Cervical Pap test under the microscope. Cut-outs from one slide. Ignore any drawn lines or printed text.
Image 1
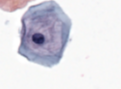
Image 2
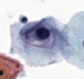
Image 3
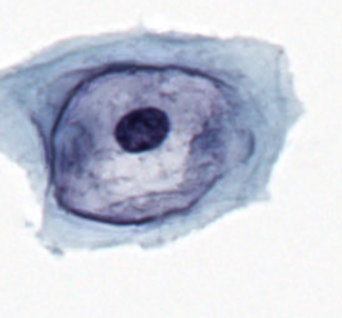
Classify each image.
Image 1: intermediate squamous cell(s)
Image 2: low-grade squamous intraepithelial lesion (LSIL)
Image 3: low-grade squamous intraepithelial lesion (LSIL)